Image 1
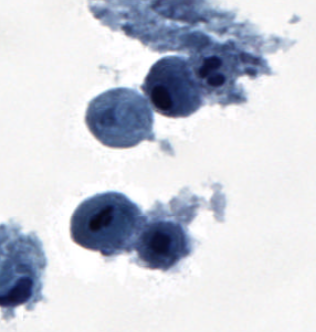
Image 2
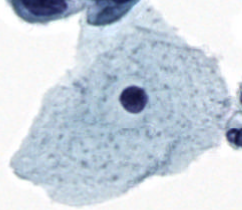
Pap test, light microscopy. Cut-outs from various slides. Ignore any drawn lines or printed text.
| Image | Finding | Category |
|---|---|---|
| 1 | parabasal cell(s) | normal cellular component |
| 2 | superficial squamous cell(s) | normal cellular component |